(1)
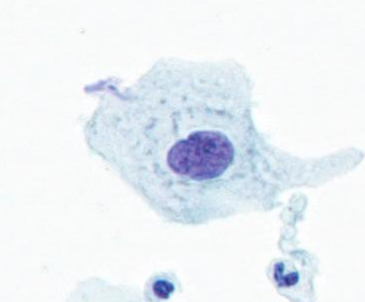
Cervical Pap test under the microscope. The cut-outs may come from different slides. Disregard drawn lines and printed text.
Low-grade squamous intraepithelial lesion (LSIL). Category: epithelial cell abnormality, squamous.
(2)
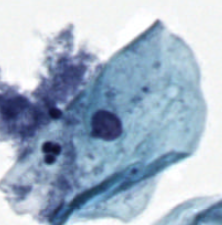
Intermediate squamous cell(s). Category: normal cellular component.
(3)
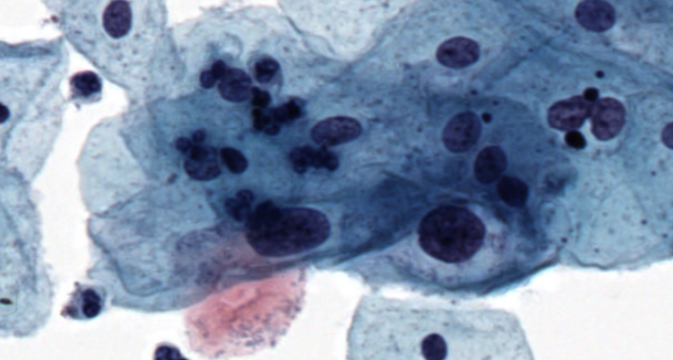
This shows ASC-US.
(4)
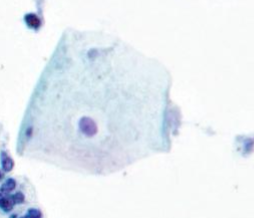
Seen here: intermediate squamous cell(s) (category: normal cellular component).
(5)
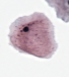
Superficial squamous cell(s).
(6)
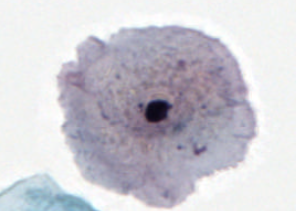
The finding here is superficial squamous cell(s).
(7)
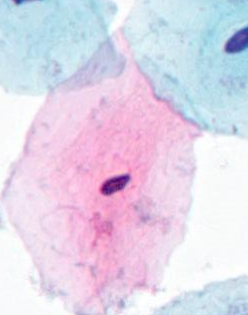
Seen here: superficial squamous cell(s) (category: normal cellular component).
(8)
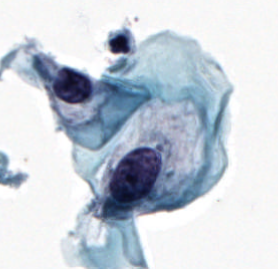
Low-grade squamous intraepithelial lesion (LSIL). Category: epithelial cell abnormality, squamous.